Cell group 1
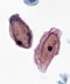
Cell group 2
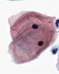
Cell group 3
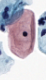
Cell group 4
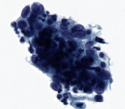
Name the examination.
Cervical cytology, Papanicolaou stain.
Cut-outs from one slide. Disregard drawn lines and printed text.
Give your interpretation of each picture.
Cell group 1: superficial squamous cell(s)
Cell group 2: superficial squamous cell(s)
Cell group 3: superficial squamous cell(s)
Cell group 4: HSIL